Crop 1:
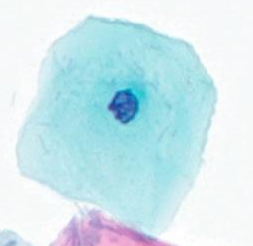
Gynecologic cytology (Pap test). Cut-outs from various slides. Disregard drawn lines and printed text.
Finding: intermediate squamous cell(s)
Category: normal cellular component
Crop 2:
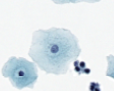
Finding: superficial squamous cell(s)
Category: normal cellular component
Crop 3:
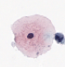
Finding: superficial squamous cell(s)
Category: normal cellular component
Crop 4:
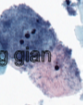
Finding: shift in flora suggestive of bacterial vaginosis
Category: organism
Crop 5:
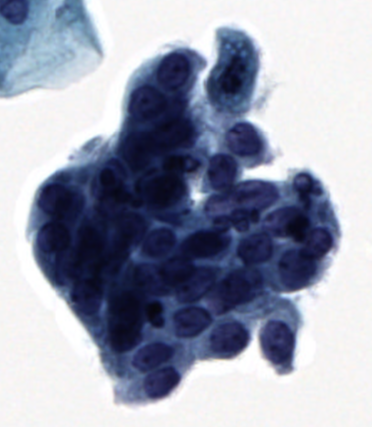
Finding: high-grade squamous intraepithelial lesion (HSIL)
Category: epithelial cell abnormality, squamous
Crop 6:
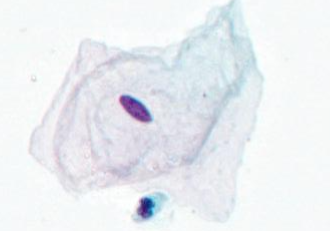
Finding: superficial squamous cell(s)
Category: normal cellular component